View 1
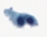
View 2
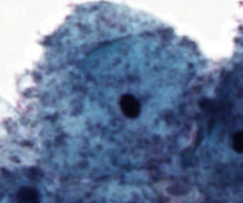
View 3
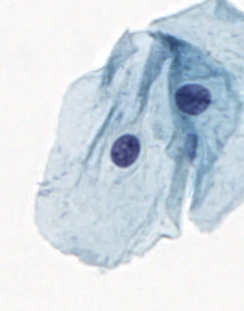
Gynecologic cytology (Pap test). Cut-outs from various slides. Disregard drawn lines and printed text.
{"view_1": "squamous metaplasia", "view_2": "Gardnerella vaginalis", "view_3": "intermediate squamous cell(s)"}